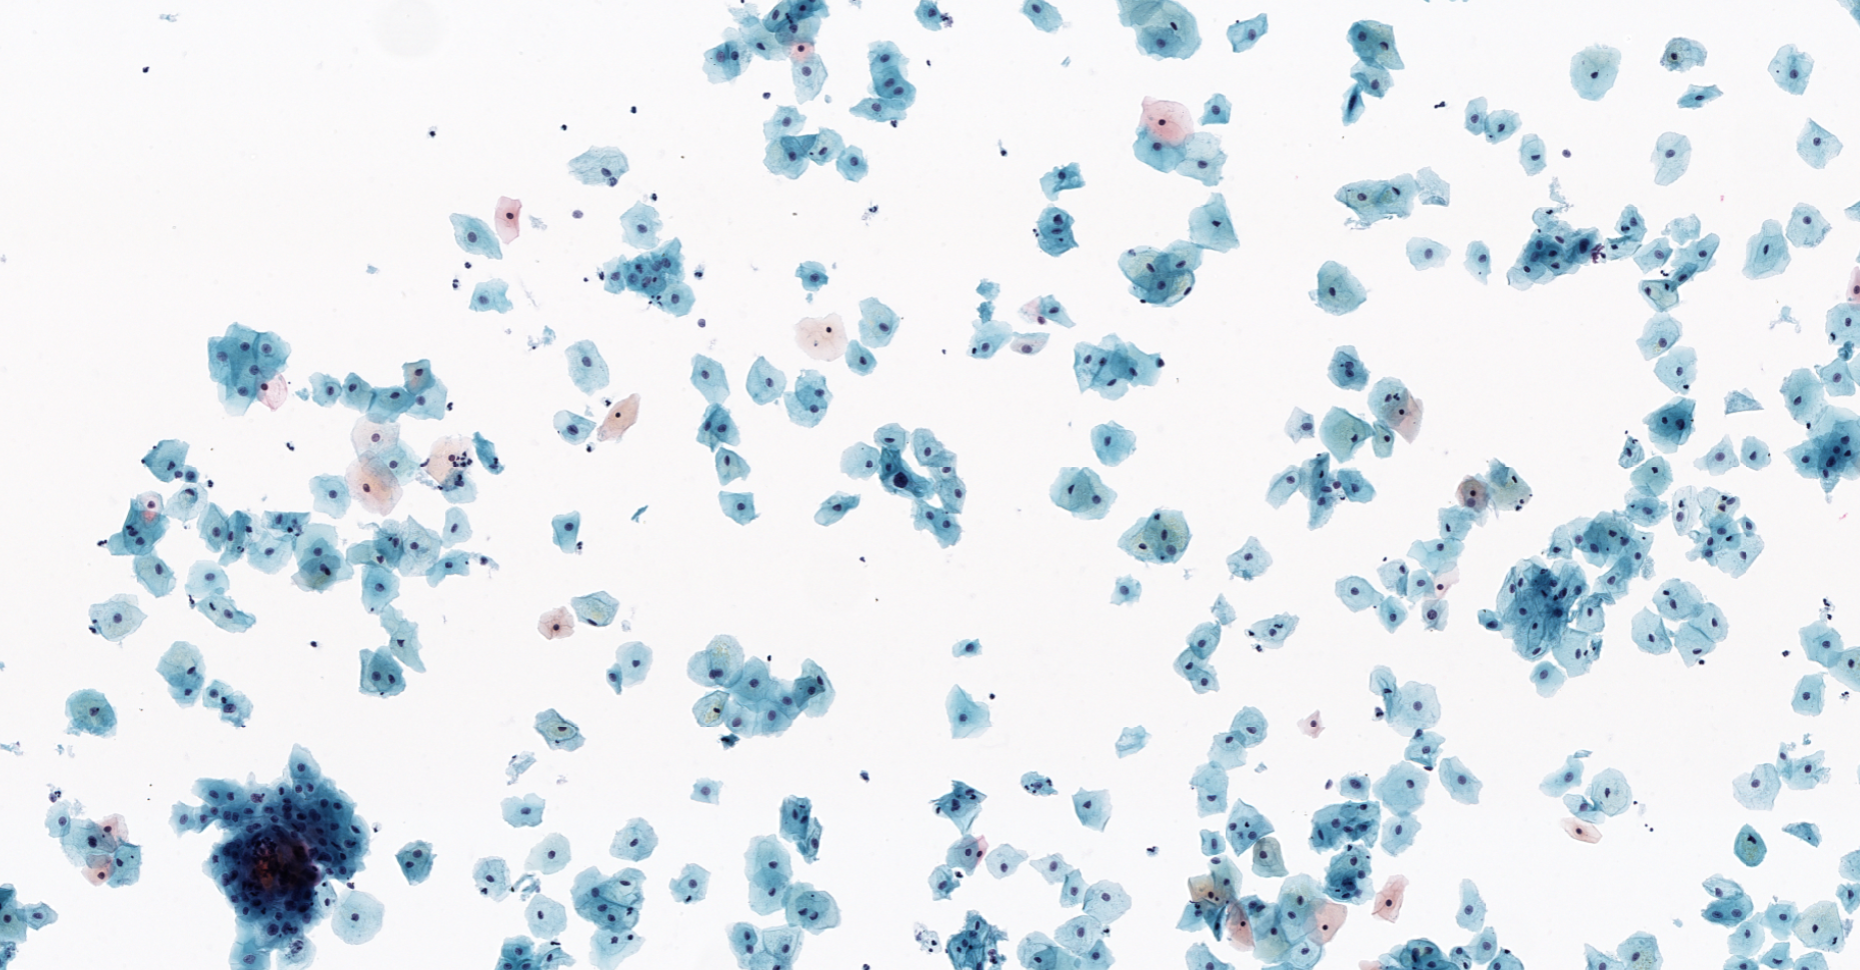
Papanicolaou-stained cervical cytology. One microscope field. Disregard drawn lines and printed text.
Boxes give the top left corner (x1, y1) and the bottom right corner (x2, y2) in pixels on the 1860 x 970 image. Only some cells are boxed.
- x1=854, y1=434, x2=937, y2=515: LSIL